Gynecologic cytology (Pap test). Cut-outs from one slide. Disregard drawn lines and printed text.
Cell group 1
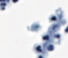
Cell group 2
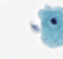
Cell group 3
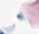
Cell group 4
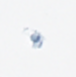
Cell group 1: Trichomonas vaginalis
Cell group 2: Trichomonas vaginalis
Cell group 3: Trichomonas vaginalis
Cell group 4: Trichomonas vaginalis